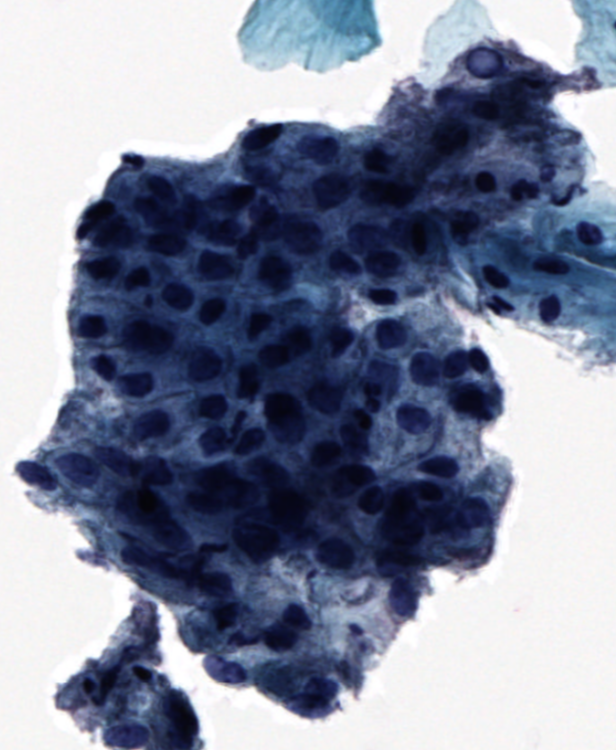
Cervical Pap test under the microscope.
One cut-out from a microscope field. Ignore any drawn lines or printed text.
Endocervical cell(s). Category: normal cellular component.